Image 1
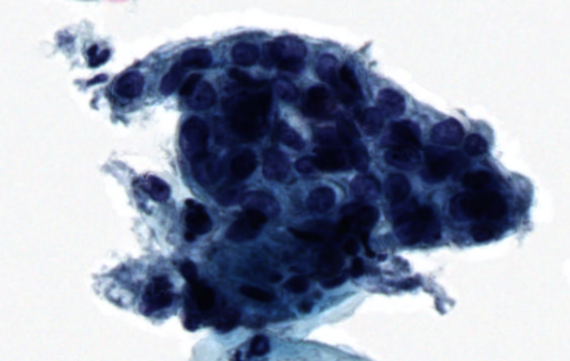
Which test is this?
Gynecologic cytology (Pap test).
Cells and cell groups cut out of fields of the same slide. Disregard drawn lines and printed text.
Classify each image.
This shows endometrial cells.
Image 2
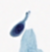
This shows squamous metaplasia.
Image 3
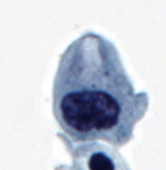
Read as HSIL.
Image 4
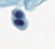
Read as atypical squamous cells of undetermined significance (ASC-US).